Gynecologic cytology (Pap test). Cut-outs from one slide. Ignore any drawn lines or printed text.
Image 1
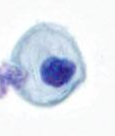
Low-grade squamous intraepithelial lesion (LSIL).
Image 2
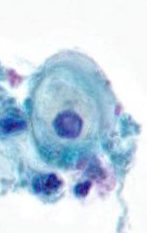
Read as intermediate squamous cell(s).
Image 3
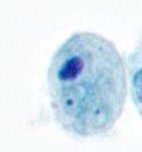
Intermediate squamous cell(s).